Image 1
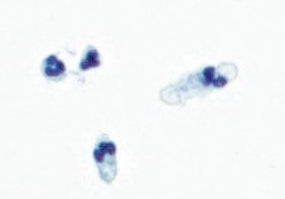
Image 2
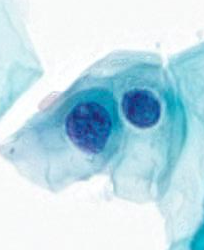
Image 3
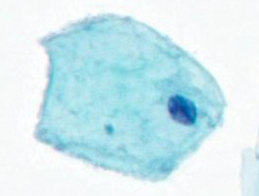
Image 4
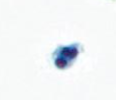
Papanicolaou-stained cervical cytology.
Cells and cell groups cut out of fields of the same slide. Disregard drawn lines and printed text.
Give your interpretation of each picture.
Image 1: neutrophil(s)
Image 2: low-grade squamous intraepithelial lesion (LSIL)
Image 3: intermediate squamous cell(s)
Image 4: neutrophil(s)